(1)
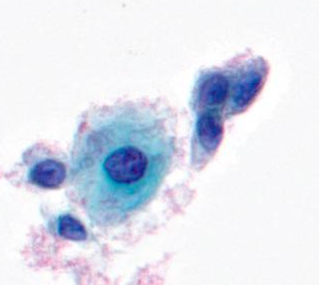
Gynecologic cytology (Pap test).
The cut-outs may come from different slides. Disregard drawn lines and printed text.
HSIL.
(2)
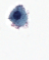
The finding here is squamous metaplasia.
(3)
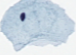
Seen here: superficial squamous cell(s) (category: normal cellular component).
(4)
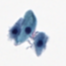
Squamous metaplasia.
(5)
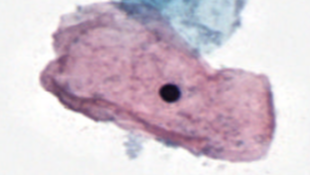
Seen here: superficial squamous cell(s) (category: normal cellular component).
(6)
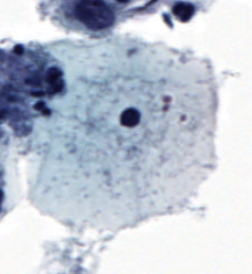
Superficial squamous cell(s).
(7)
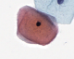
Read as superficial squamous cell(s).
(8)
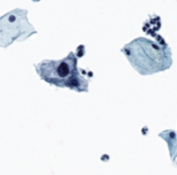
Interpretation: low-grade squamous intraepithelial lesion (LSIL).